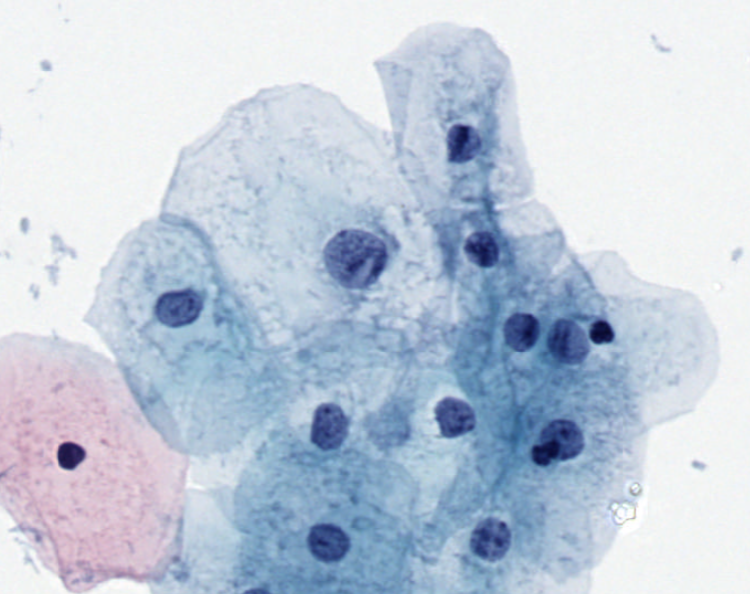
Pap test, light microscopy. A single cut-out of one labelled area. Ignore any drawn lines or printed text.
Finding: atypical squamous cells of undetermined significance (ASC-US)
Category: epithelial cell abnormality, squamous